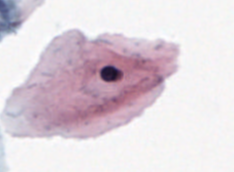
Gynecologic cytology (Pap test).
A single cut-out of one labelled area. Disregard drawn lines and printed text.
Seen here: superficial squamous cell(s) (category: normal cellular component).